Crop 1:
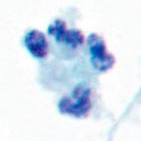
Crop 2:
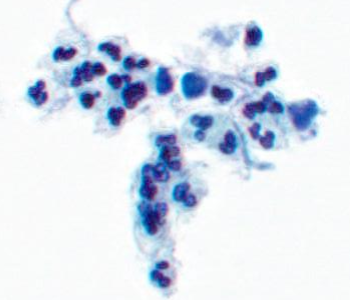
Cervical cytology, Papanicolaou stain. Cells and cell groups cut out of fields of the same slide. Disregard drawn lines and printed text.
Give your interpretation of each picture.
Crop 1: neutrophil(s)
Crop 2: neutrophil(s)